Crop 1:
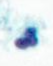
Cervical cytology, Papanicolaou stain.
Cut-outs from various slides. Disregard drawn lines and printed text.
{"finding": "neutrophil(s)"}
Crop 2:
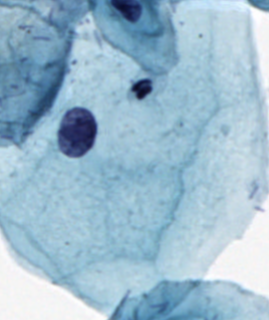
{"finding": "intermediate squamous cell(s)", "category": "normal cellular component"}
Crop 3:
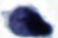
{"finding": "endocervical cell(s)", "category": "normal cellular component"}
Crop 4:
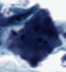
{"finding": "Gardnerella vaginalis", "category": "organism"}
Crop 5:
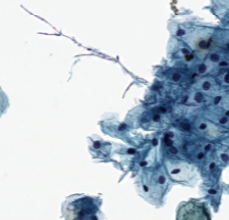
{"finding": "Candida spp.", "category": "organism"}
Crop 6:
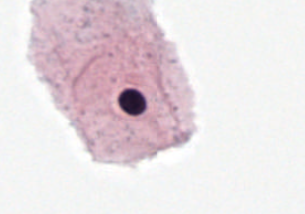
{"finding": "superficial squamous cell(s)", "category": "normal cellular component"}
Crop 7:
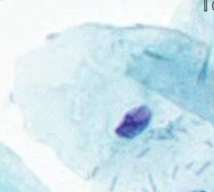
{"finding": "superficial squamous cell(s)", "category": "normal cellular component"}
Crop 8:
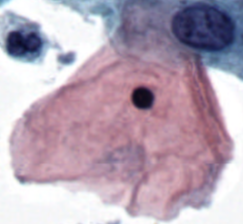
{"finding": "superficial squamous cell(s)", "category": "normal cellular component"}